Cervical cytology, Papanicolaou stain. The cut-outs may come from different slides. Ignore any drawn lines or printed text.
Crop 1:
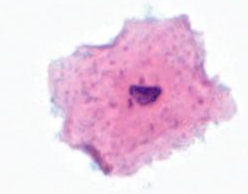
This shows superficial squamous cell(s).
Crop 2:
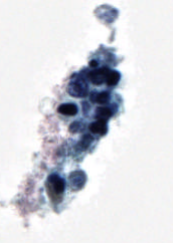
Interpretation: polymorphonuclear neutrophil(s).
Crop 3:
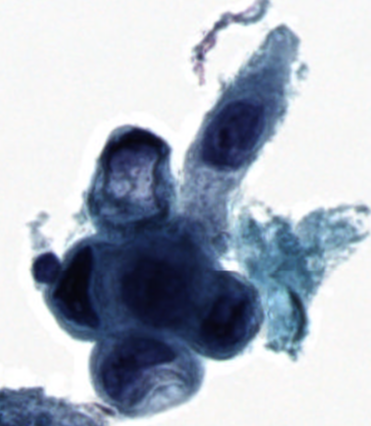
The finding here is atypical glandular cells, favor neoplastic.
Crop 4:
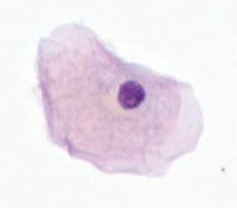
This shows superficial squamous cell(s).